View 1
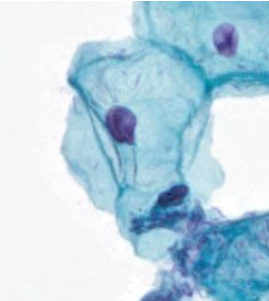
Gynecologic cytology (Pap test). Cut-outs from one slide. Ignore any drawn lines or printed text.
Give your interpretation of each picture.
Intermediate squamous cell(s). Category: normal cellular component.
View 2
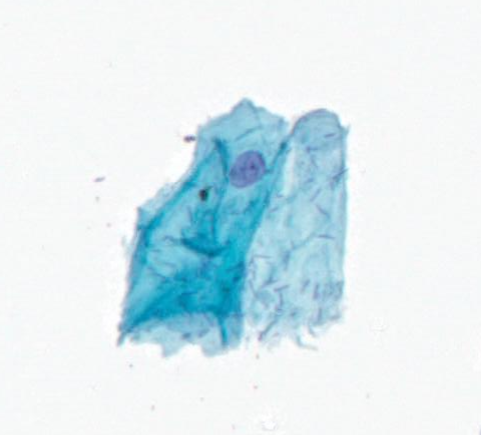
Interpretation: intermediate squamous cell(s).
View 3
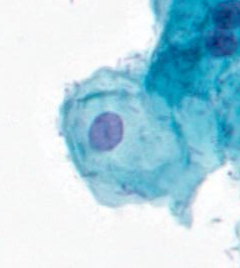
Interpretation: intermediate squamous cell(s).